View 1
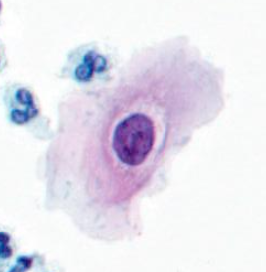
Pap test, light microscopy.
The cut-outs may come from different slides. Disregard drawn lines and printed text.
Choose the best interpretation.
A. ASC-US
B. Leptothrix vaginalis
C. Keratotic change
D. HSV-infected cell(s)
A. ASC-US
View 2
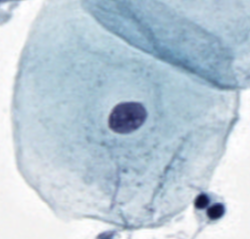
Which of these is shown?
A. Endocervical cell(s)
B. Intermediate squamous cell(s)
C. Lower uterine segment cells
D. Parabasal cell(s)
B. Intermediate squamous cell(s)
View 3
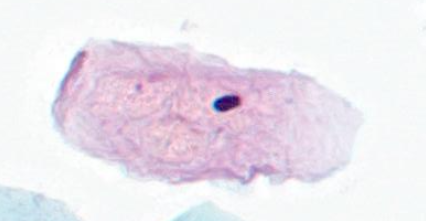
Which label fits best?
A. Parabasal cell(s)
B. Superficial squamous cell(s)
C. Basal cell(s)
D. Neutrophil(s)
B. Superficial squamous cell(s)